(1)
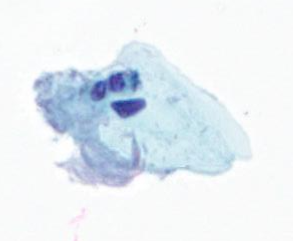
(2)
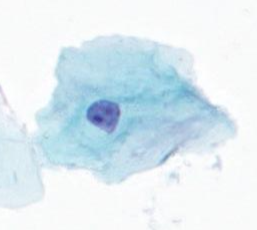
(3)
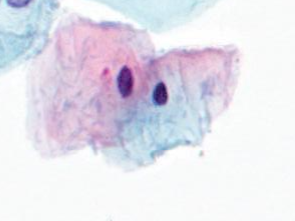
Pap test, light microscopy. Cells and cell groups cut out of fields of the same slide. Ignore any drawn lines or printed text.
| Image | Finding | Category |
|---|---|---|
| 1 | intermediate squamous cell(s) | normal cellular component |
| 2 | intermediate squamous cell(s) | normal cellular component |
| 3 | superficial squamous cell(s) | normal cellular component |